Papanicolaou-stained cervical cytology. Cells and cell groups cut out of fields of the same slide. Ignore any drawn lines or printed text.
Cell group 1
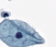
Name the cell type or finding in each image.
Intermediate squamous cell(s). Category: normal cellular component.
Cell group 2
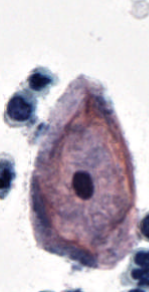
This shows superficial squamous cell(s).
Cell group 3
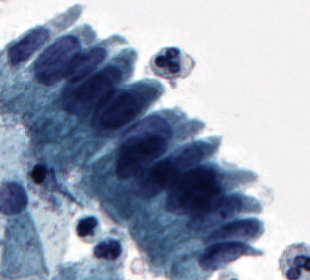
The finding here is endocervical glandular cell(s).
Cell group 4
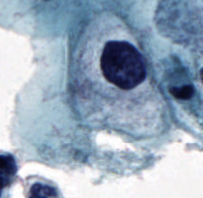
Seen here: LSIL (category: epithelial cell abnormality, squamous).
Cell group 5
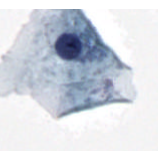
Seen here: intermediate squamous cell(s) (category: normal cellular component).